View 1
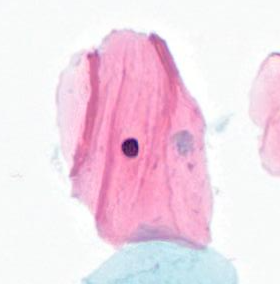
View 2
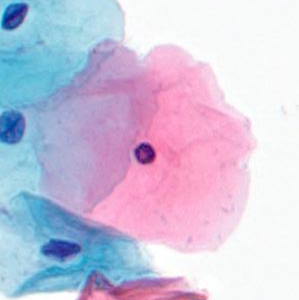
Papanicolaou-stained cervical cytology.
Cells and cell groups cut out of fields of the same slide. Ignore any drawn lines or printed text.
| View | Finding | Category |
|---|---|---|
| 1 | superficial squamous cell(s) | normal cellular component |
| 2 | superficial squamous cell(s) | normal cellular component |